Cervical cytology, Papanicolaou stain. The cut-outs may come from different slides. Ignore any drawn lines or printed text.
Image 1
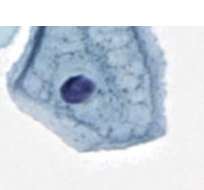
Seen here: intermediate squamous cell(s) (category: normal cellular component).
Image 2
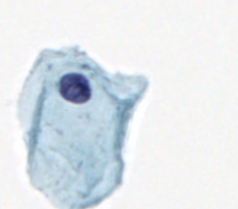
Seen here: intermediate squamous cell(s) (category: normal cellular component).
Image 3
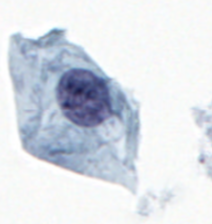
Seen here: atypical squamous cells of undetermined significance (ASC-US) (category: epithelial cell abnormality, squamous).
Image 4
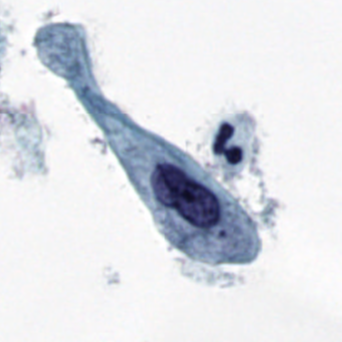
Squamous metaplasia. Category: non-neoplastic finding.
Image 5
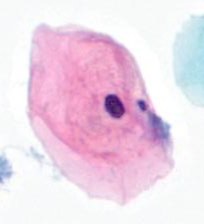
Interpretation: superficial squamous cell(s).
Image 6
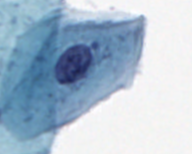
Intermediate squamous cell(s). Category: normal cellular component.
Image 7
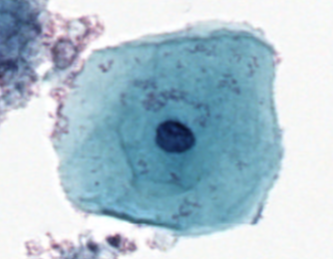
Intermediate squamous cell(s).
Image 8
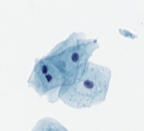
Intermediate squamous cell(s). Category: normal cellular component.